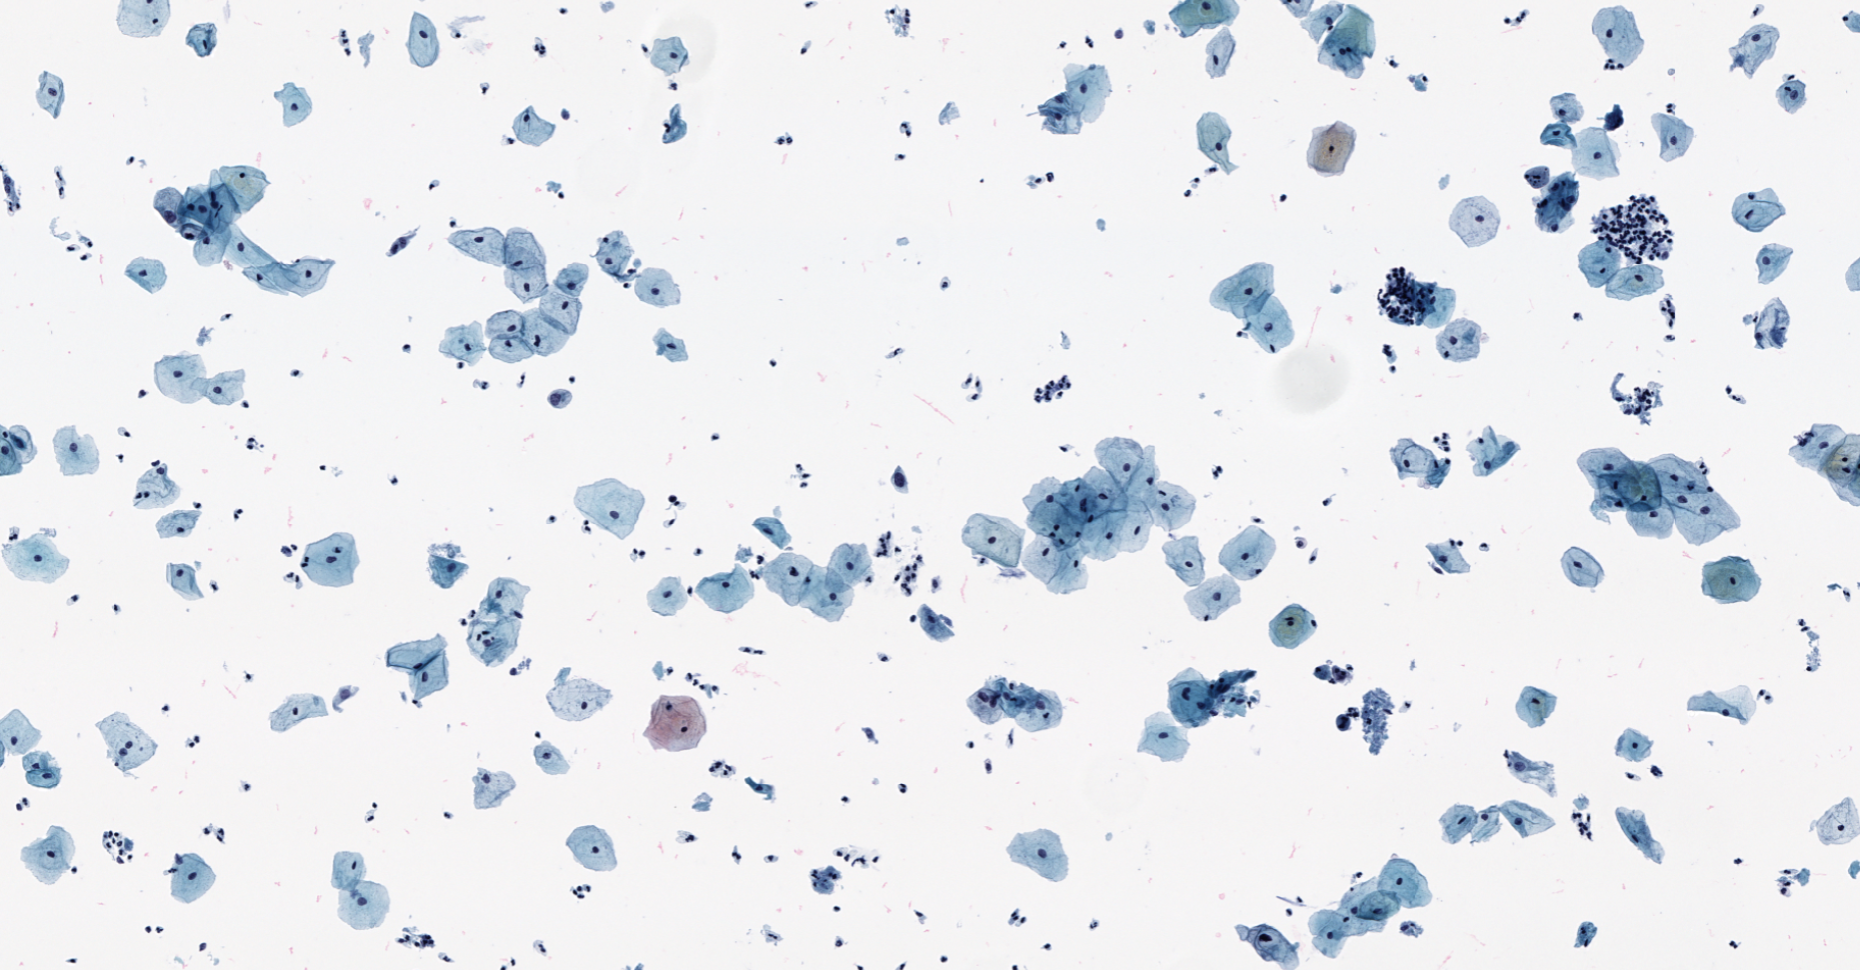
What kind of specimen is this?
Cervical cytology, Papanicolaou stain.
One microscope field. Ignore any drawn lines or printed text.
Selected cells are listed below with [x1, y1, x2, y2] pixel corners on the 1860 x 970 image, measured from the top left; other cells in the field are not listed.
- [876, 434, 933, 519]: atypical squamous cells, cannot exclude HSIL (ASC-H)